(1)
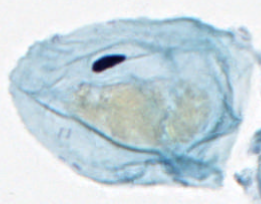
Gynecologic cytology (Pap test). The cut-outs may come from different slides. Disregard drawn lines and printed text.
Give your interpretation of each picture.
The finding here is intermediate squamous cell(s).
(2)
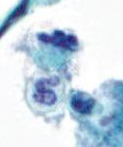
The finding here is polymorphonuclear neutrophil(s).
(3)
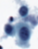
The finding here is atypical squamous cells, cannot exclude HSIL (ASC-H).